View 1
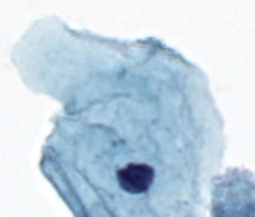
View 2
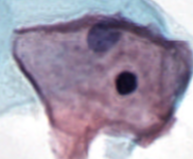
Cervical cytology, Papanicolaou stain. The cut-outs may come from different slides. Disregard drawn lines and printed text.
View 1: intermediate squamous cell(s)
View 2: superficial squamous cell(s)